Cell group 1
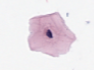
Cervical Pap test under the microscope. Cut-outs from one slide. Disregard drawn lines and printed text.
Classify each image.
Superficial squamous cell(s).
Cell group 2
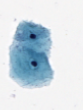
Intermediate squamous cell(s). Category: normal cellular component.
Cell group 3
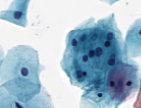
This shows intermediate squamous cell(s).
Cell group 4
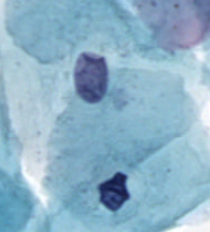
This shows intermediate squamous cell(s).
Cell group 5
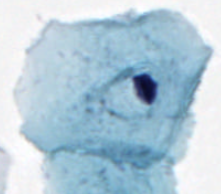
Intermediate squamous cell(s). Category: normal cellular component.
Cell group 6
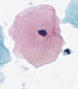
Superficial squamous cell(s).